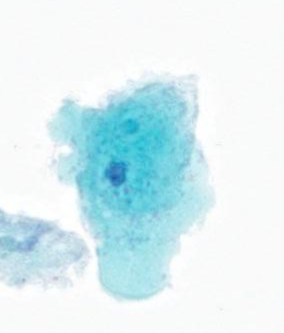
Cervical cytology, Papanicolaou stain.
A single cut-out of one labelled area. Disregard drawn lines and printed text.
This shows Trichomonas vaginalis.